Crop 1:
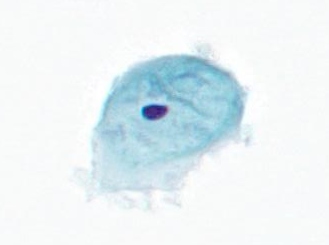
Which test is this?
Pap test, light microscopy.
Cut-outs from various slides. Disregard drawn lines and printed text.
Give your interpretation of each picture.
Superficial squamous cell(s).
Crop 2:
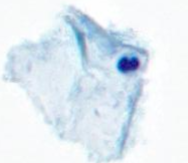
This shows superficial squamous cell(s).
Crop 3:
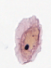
The finding here is superficial squamous cell(s).